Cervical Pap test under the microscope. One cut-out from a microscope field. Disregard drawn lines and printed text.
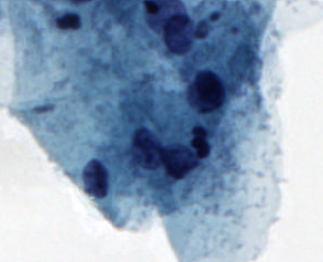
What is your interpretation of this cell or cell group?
Intermediate squamous cell(s). Category: normal cellular component.